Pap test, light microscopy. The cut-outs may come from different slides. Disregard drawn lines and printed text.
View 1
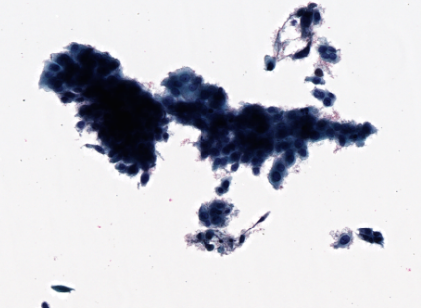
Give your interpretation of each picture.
Parabasal cell(s). Category: normal cellular component.
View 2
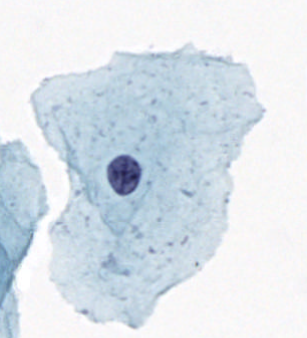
Seen here: intermediate squamous cell(s) (category: normal cellular component).
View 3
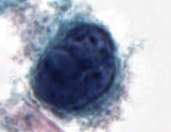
Read as HSV-infected cell(s).
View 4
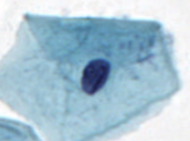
Intermediate squamous cell(s). Category: normal cellular component.